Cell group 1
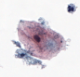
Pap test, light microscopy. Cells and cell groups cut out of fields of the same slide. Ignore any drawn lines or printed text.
Finding: superficial squamous cell(s)
Category: normal cellular component
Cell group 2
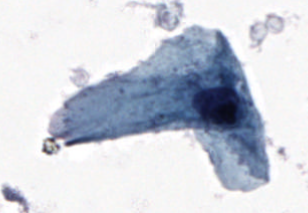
Finding: intermediate squamous cell(s)
Category: normal cellular component
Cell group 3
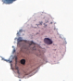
Finding: superficial squamous cell(s)
Category: normal cellular component
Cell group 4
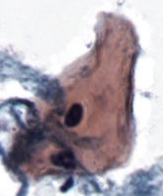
Finding: superficial squamous cell(s)
Category: normal cellular component
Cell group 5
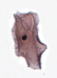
Finding: superficial squamous cell(s)
Category: normal cellular component
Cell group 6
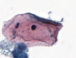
Finding: superficial squamous cell(s)
Category: normal cellular component
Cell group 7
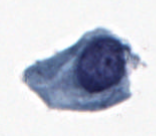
Finding: ASC-H
Category: epithelial cell abnormality, squamous
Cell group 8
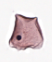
Finding: superficial squamous cell(s)
Category: normal cellular component